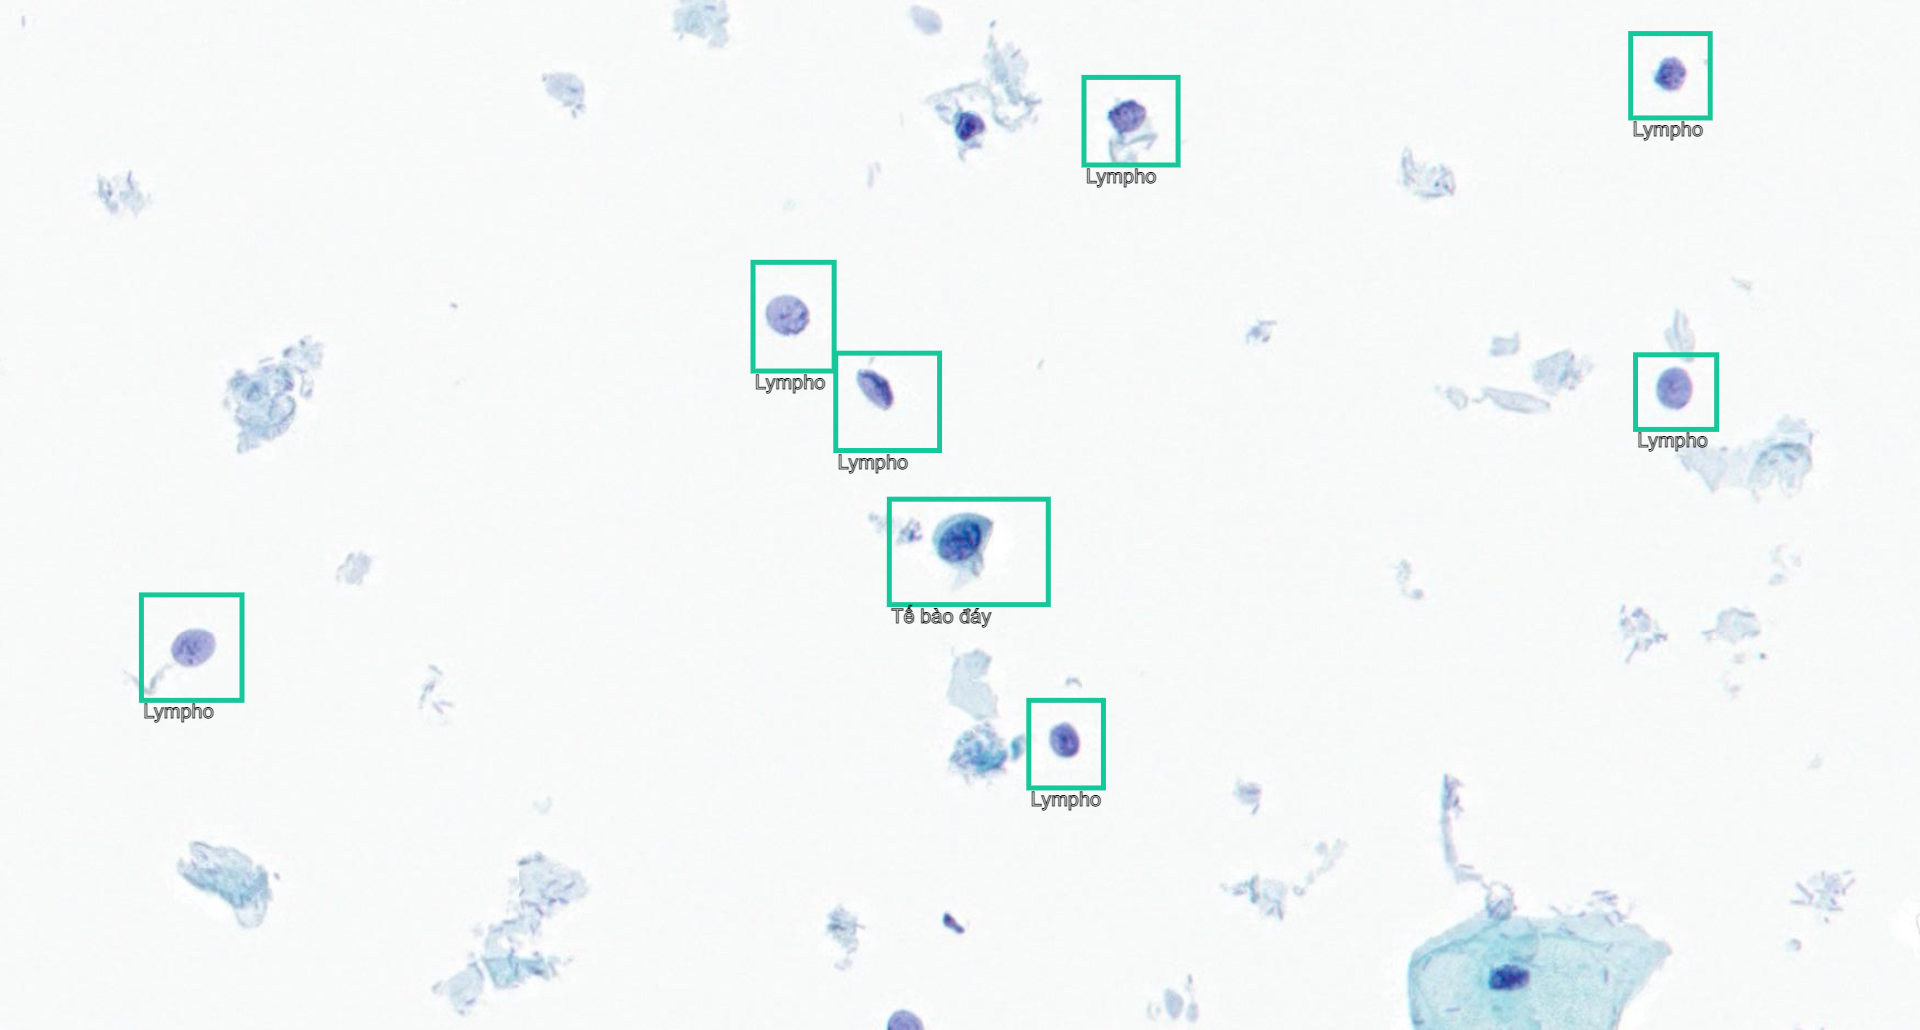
Pap test, light microscopy.
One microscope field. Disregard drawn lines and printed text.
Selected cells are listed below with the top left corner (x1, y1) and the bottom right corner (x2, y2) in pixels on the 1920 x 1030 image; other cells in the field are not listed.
- x1=141, y1=595, x2=242, y2=700: lymphocyte(s)
- x1=753, y1=262, x2=834, y2=371: lymphocyte(s)
- x1=836, y1=353, x2=940, y2=451: lymphocyte(s)
- x1=889, y1=499, x2=1048, y2=605: parabasal cell(s)
- x1=1029, y1=700, x2=1103, y2=788: lymphocyte(s)
- x1=1636, y1=355, x2=1717, y2=429: lymphocyte(s)